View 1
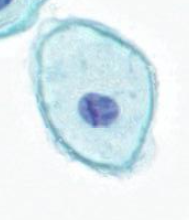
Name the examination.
Cervical Pap test under the microscope.
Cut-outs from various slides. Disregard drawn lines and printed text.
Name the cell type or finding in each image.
Read as squamous cell(s) with a perinuclear halo.
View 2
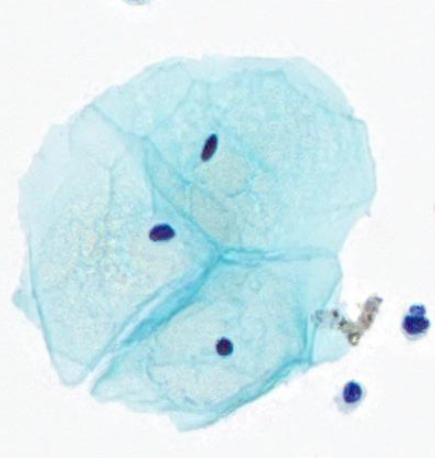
Seen here: superficial squamous cell(s) (category: normal cellular component).
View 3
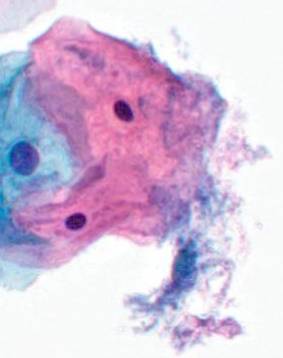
The finding here is superficial squamous cell(s).
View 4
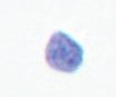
Read as lymphocyte(s).